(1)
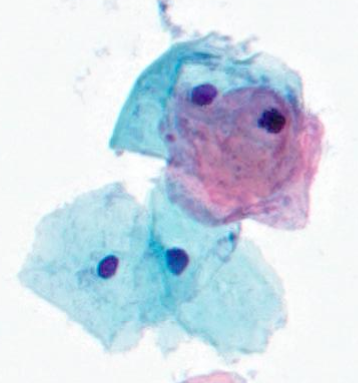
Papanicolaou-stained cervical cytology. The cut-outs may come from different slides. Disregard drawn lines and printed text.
This shows superficial squamous cell(s).
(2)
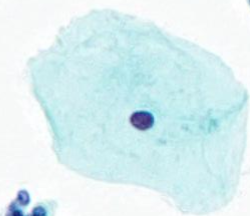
Interpretation: superficial squamous cell(s).
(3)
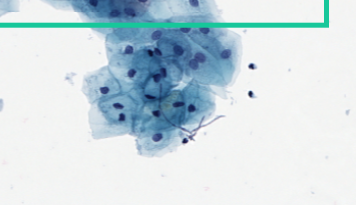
Seen here: Candida spp. (category: organism).
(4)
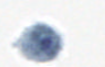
Seen here: Trichomonas vaginalis (category: organism).
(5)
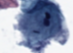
Seen here: Gardnerella vaginalis (shift in flora suggestive of bacterial vaginosis) (category: organism).
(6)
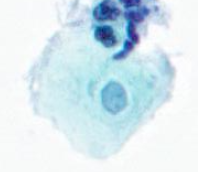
Atypical squamous cells of undetermined significance (ASC-US). Category: epithelial cell abnormality, squamous.